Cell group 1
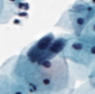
Cervical cytology, Papanicolaou stain.
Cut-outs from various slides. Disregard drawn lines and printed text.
Seen here: endocervical glandular cell(s) (category: normal cellular component).
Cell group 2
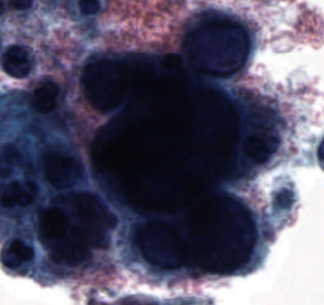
Seen here: cell(s) infected with herpes simplex virus (HSV) (category: organism).
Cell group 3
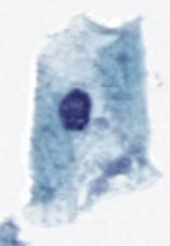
Interpretation: intermediate squamous cell(s).
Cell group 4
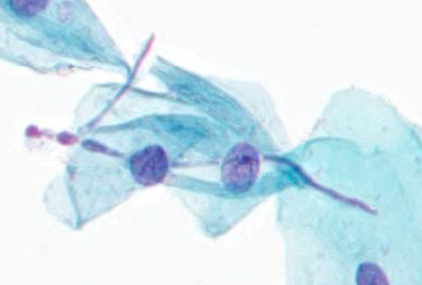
Seen here: Candida spp. (category: organism).
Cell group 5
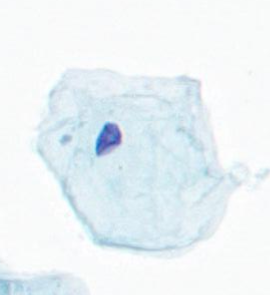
Seen here: superficial squamous cell(s) (category: normal cellular component).
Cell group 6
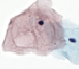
Read as superficial squamous cell(s).
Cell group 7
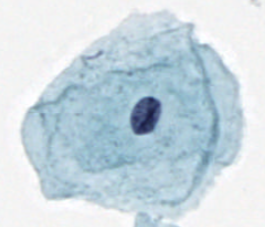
Seen here: intermediate squamous cell(s) (category: normal cellular component).
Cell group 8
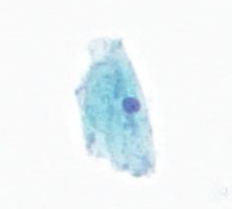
Interpretation: intermediate squamous cell(s).